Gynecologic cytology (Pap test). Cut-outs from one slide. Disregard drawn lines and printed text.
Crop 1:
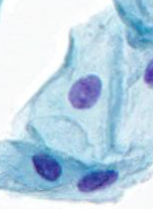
Intermediate squamous cell(s).
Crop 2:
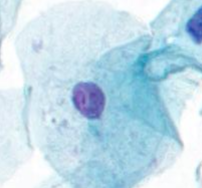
Interpretation: intermediate squamous cell(s).
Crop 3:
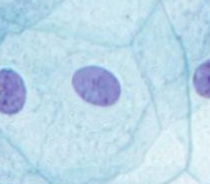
This shows intermediate squamous cell(s).
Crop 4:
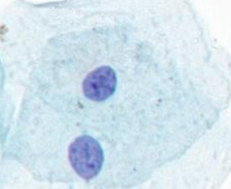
Seen here: intermediate squamous cell(s) (category: normal cellular component).
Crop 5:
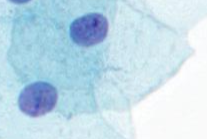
The finding here is intermediate squamous cell(s).
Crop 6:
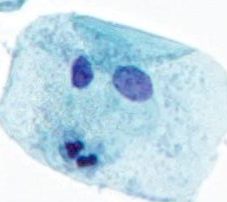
Interpretation: intermediate squamous cell(s).